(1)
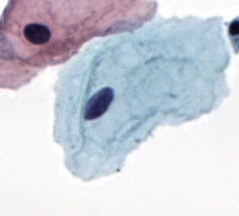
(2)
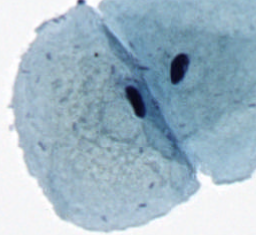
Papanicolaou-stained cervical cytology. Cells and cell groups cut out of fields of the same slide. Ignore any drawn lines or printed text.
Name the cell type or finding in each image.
Image 1: superficial squamous cell(s)
Image 2: superficial squamous cell(s)